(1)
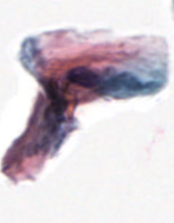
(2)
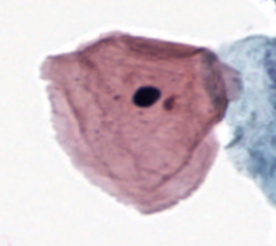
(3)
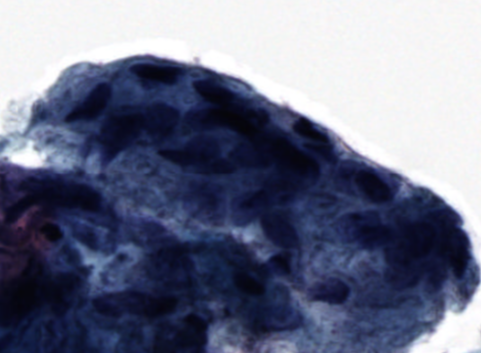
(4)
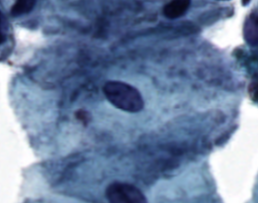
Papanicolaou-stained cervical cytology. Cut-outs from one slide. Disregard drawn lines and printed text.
{"image_1": "superficial squamous cell(s)", "image_2": "superficial squamous cell(s)", "image_3": "endocervical cell(s)", "image_4": "intermediate squamous cell(s)"}